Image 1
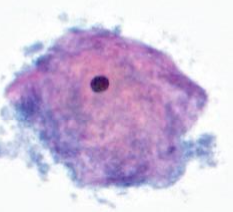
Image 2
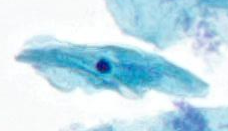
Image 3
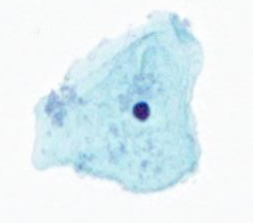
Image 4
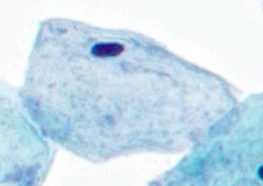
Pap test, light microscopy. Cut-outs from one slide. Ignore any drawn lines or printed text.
Image 1: Gardnerella vaginalis (shift in flora suggestive of bacterial vaginosis)
Image 2: intermediate squamous cell(s)
Image 3: intermediate squamous cell(s)
Image 4: intermediate squamous cell(s)